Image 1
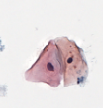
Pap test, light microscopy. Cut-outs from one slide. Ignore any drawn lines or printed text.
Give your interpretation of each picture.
Read as superficial squamous cell(s).
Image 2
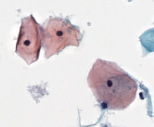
Interpretation: superficial squamous cell(s).
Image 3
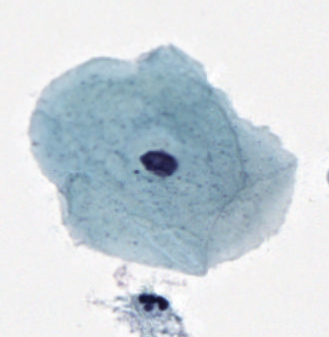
This shows intermediate squamous cell(s).
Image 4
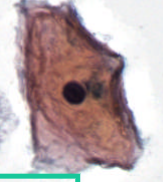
Superficial squamous cell(s). Category: normal cellular component.
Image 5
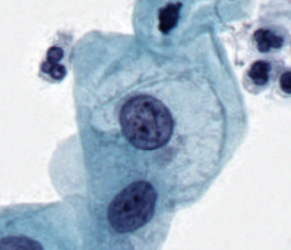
This shows ASC-US.
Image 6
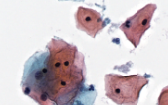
Interpretation: superficial squamous cell(s).
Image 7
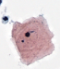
Superficial squamous cell(s).
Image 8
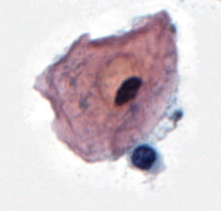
This shows superficial squamous cell(s).